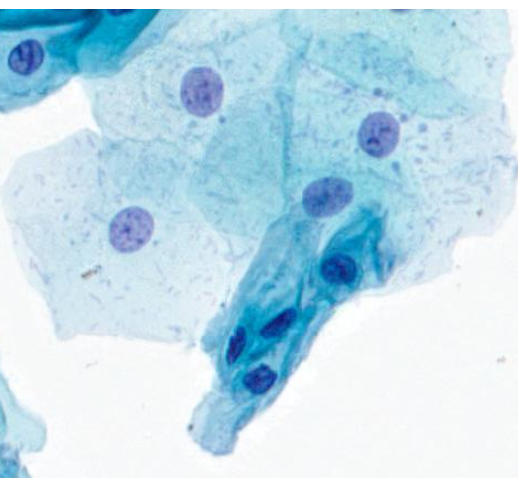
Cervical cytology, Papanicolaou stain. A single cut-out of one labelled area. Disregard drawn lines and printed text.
Intermediate squamous cell(s). Category: normal cellular component.